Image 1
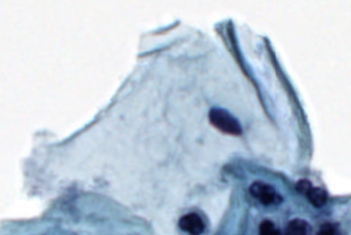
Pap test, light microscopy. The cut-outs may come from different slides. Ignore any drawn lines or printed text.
Interpretation: superficial squamous cell(s).
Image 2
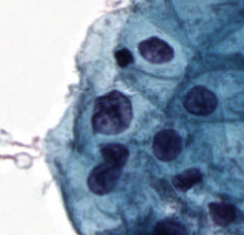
Low-grade squamous intraepithelial lesion (LSIL). Category: epithelial cell abnormality, squamous.
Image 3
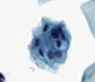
Atypical squamous cells of undetermined significance (ASC-US).
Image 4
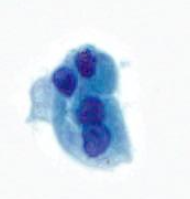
Squamous metaplasia.
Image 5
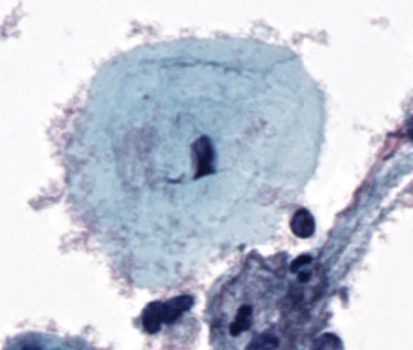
The finding here is intermediate squamous cell(s).
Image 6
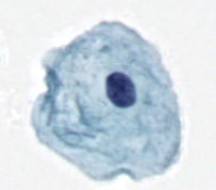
Interpretation: intermediate squamous cell(s).